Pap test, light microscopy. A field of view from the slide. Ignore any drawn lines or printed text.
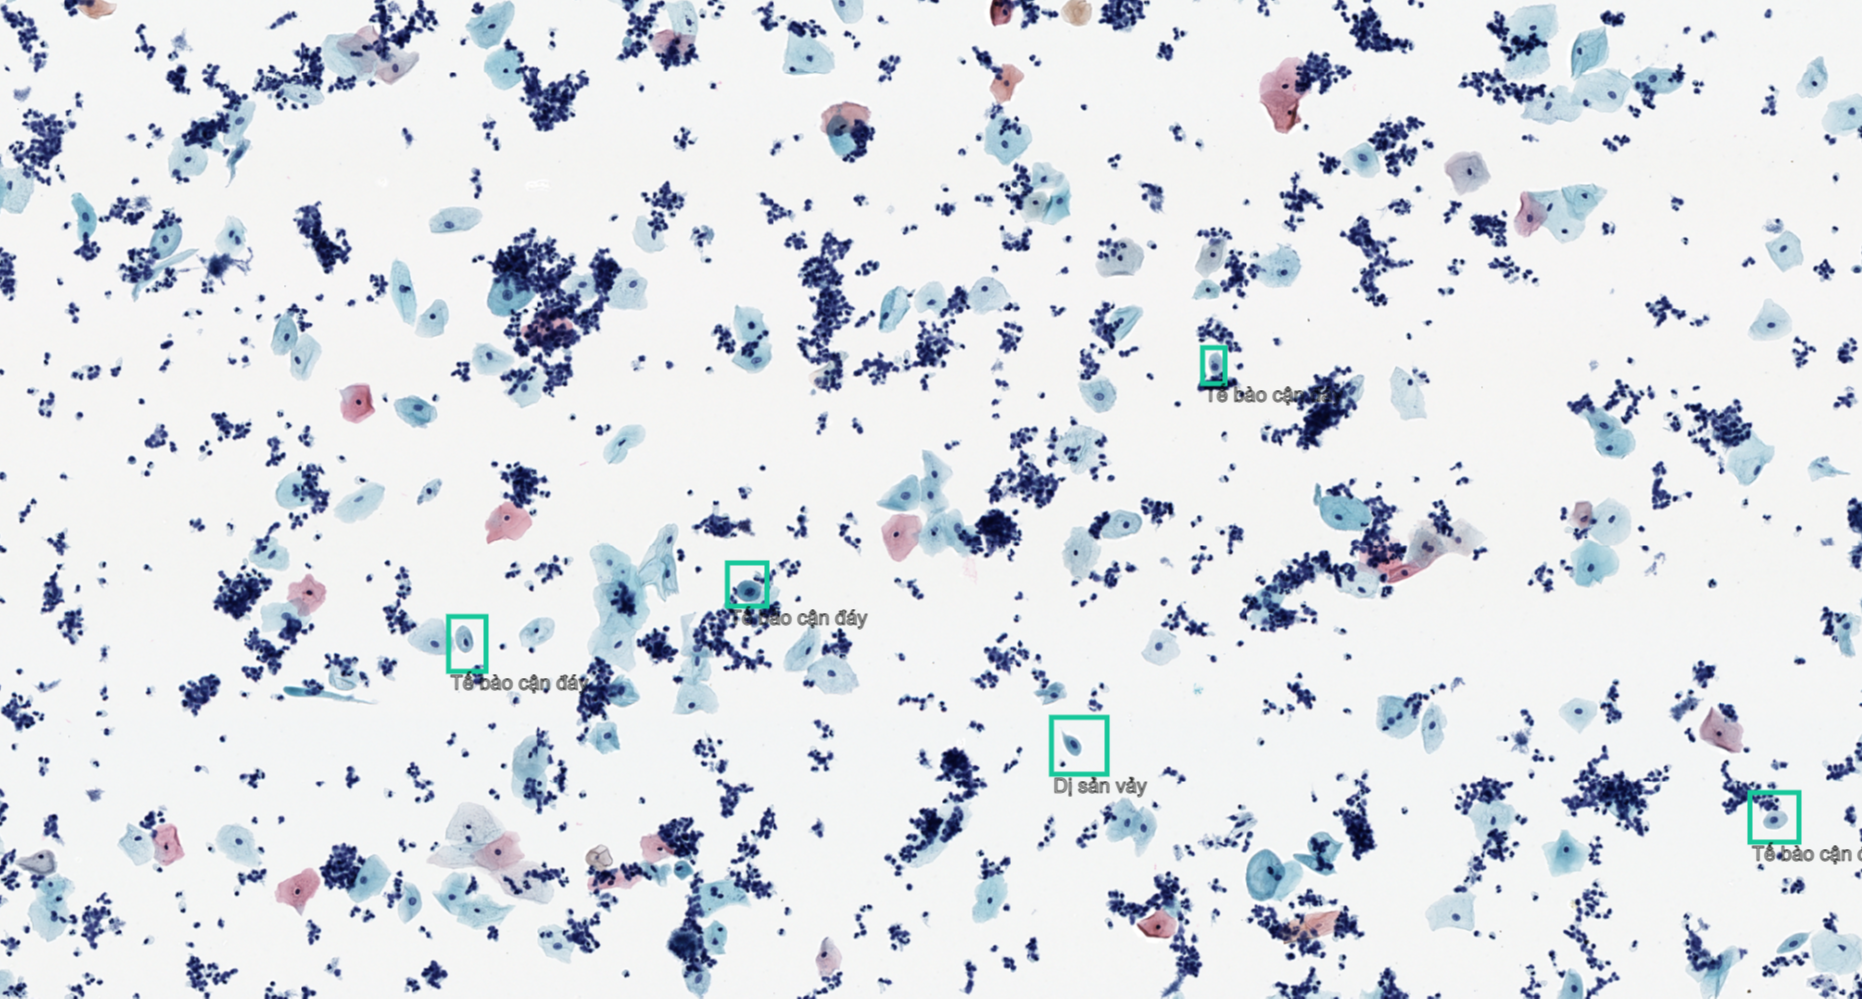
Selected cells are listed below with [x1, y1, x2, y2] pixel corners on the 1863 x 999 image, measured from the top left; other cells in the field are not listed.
1. Neutrophil(s): [142, 676, 232, 735]
2. Parabasal cell(s): [449, 617, 487, 672]
3. Neutrophil(s): [670, 115, 711, 153]
4. Parabasal cell(s): [728, 563, 767, 607]
5. Neutrophil(s): [744, 188, 805, 240]
6. Squamous metaplasia: [1052, 718, 1108, 775]
7. Neutrophil(s): [1351, 258, 1412, 328]
8. Neutrophil(s): [1675, 382, 1756, 448]
9. Parabasal cell(s): [1750, 793, 1799, 843]